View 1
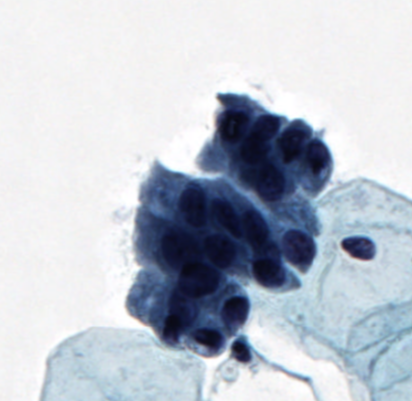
Gynecologic cytology (Pap test).
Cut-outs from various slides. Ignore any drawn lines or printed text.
Seen here: endocervical glandular cell(s) (category: normal cellular component).
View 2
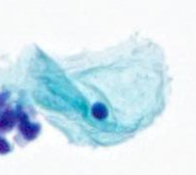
Seen here: superficial squamous cell(s) (category: normal cellular component).
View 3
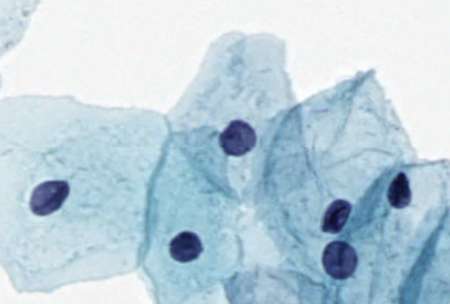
This shows intermediate squamous cell(s).
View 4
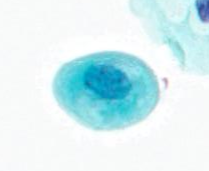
Read as squamous metaplasia.
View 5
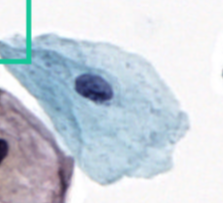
Intermediate squamous cell(s). Category: normal cellular component.
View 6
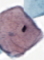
Seen here: superficial squamous cell(s) (category: normal cellular component).